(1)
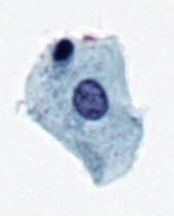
Pap test, light microscopy.
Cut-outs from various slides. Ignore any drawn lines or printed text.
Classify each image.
Interpretation: intermediate squamous cell(s).
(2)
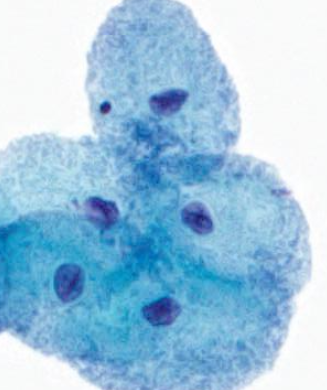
This shows Gardnerella vaginalis (shift in flora suggestive of bacterial vaginosis).
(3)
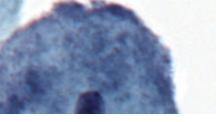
Intermediate squamous cell(s). Category: normal cellular component.
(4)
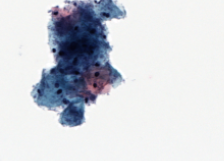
Interpretation: Gardnerella vaginalis (shift in flora suggestive of bacterial vaginosis).